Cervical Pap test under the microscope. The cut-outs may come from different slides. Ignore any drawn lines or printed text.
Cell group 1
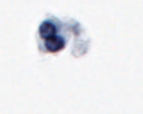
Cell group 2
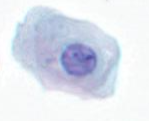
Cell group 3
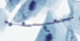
{"cell_group_1": "neutrophil(s)", "cell_group_2": "squamous cell(s) with repair", "cell_group_3": "Candida spp."}